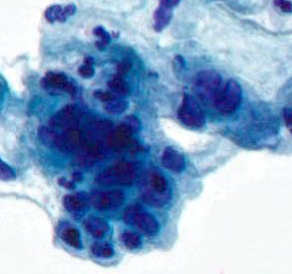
Gynecologic cytology (Pap test).
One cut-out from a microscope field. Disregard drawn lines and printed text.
{"finding": "atypical glandular cells, favor neoplastic", "category": "epithelial cell abnormality, glandular"}